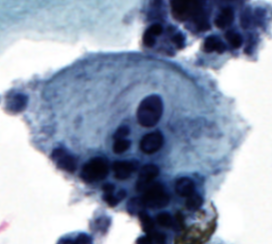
Pap test, light microscopy.
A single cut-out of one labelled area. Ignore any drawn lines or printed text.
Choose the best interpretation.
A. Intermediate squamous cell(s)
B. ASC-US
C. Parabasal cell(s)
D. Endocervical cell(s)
A. Intermediate squamous cell(s)